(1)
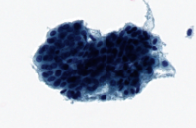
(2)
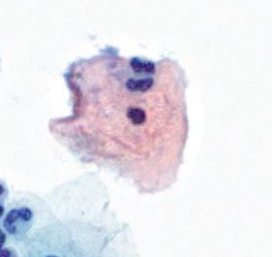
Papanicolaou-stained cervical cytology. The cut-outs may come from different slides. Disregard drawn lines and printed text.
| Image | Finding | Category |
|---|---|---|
| 1 | parabasal cell(s) | normal cellular component |
| 2 | superficial squamous cell(s) | normal cellular component |